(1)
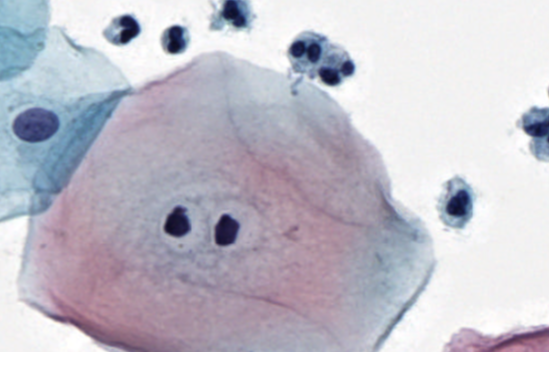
Gynecologic cytology (Pap test).
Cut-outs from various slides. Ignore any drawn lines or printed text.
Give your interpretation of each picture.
Superficial squamous cell(s). Category: normal cellular component.
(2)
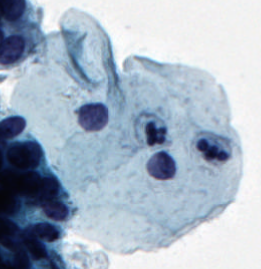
The finding here is intermediate squamous cell(s).
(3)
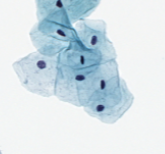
Intermediate squamous cell(s). Category: normal cellular component.
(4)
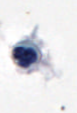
The finding here is neutrophil(s).
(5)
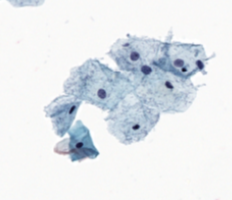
Intermediate squamous cell(s). Category: normal cellular component.